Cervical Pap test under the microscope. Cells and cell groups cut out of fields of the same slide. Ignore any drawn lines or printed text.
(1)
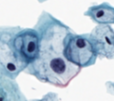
This shows low-grade squamous intraepithelial lesion (LSIL).
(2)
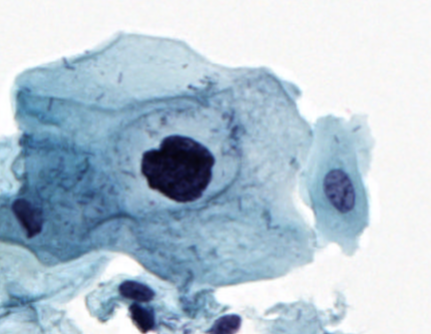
The finding here is low-grade squamous intraepithelial lesion (LSIL).